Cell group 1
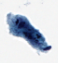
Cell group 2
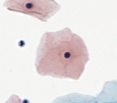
Cervical Pap test under the microscope.
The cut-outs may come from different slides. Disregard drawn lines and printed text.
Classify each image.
Cell group 1: squamous metaplasia
Cell group 2: superficial squamous cell(s)